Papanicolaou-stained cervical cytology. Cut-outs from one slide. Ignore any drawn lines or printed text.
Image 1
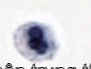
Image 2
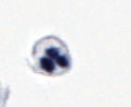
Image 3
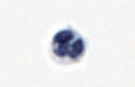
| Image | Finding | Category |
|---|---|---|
| 1 | polymorphonuclear neutrophil(s) | - |
| 2 | polymorphonuclear neutrophil(s) | - |
| 3 | polymorphonuclear neutrophil(s) | - |